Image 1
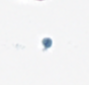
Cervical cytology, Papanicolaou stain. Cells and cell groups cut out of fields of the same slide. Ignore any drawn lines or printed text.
Read as Trichomonas vaginalis.
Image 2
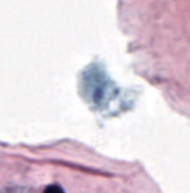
The finding here is Trichomonas vaginalis.
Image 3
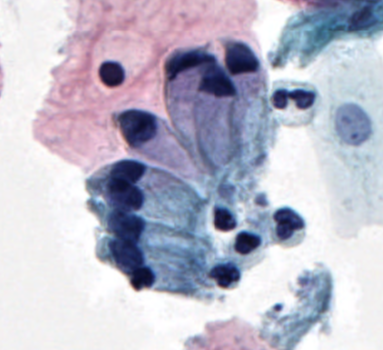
This shows endocervical glandular cell(s).
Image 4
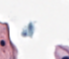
Trichomonas vaginalis.
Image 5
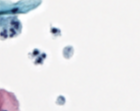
Seen here: Trichomonas vaginalis (category: organism).